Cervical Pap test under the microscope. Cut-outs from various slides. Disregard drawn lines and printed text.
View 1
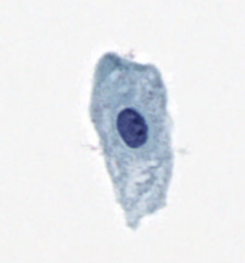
Intermediate squamous cell(s).
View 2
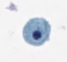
This shows squamous metaplasia.
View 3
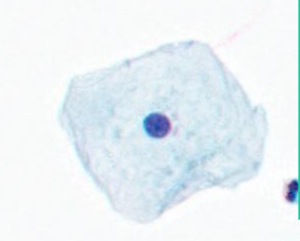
Superficial squamous cell(s). Category: normal cellular component.